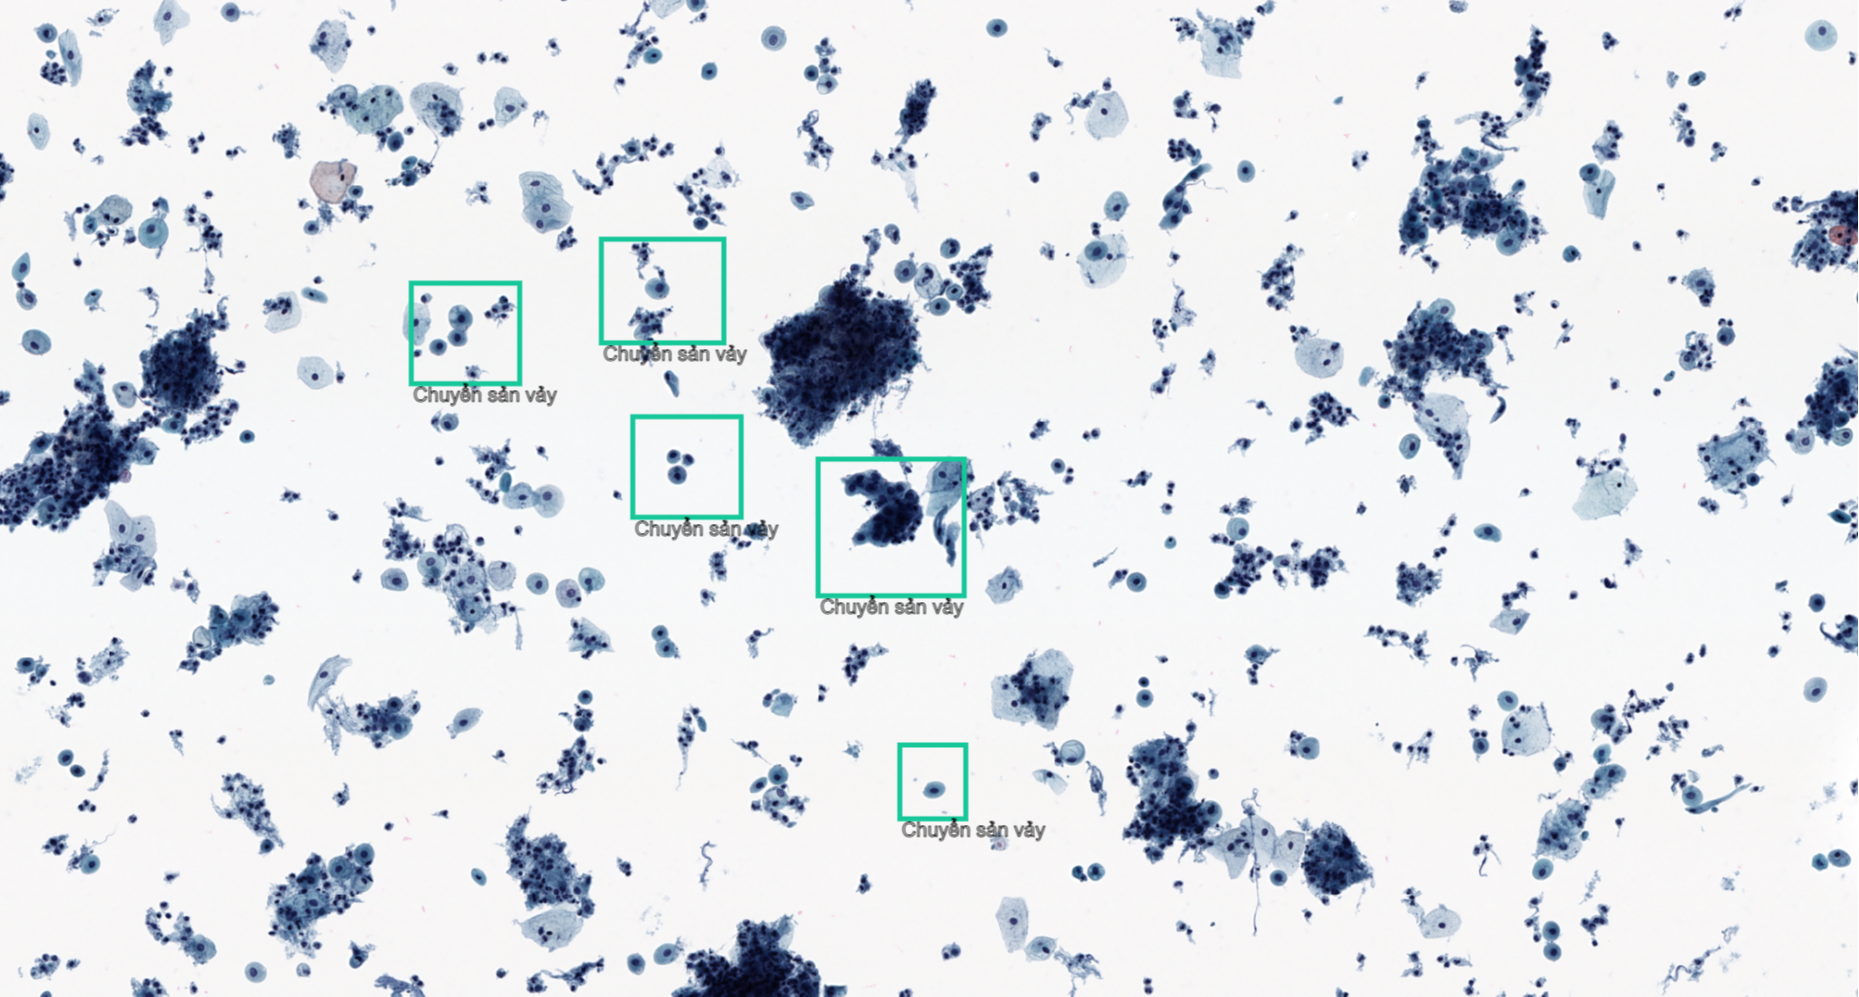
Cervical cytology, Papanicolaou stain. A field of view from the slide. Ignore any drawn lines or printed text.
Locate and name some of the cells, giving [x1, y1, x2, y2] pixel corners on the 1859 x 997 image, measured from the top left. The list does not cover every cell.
1. Squamous metaplasia: [412, 284, 520, 384]
2. Squamous metaplasia: [439, 692, 511, 758]
3. Squamous metaplasia: [602, 240, 724, 343]
4. Squamous metaplasia: [633, 417, 742, 518]
5. Squamous metaplasia: [819, 460, 965, 596]
6. Squamous metaplasia: [900, 746, 966, 819]
7. Squamous metaplasia: [1098, 546, 1175, 607]
8. Squamous metaplasia: [1379, 422, 1449, 488]
9. Squamous metaplasia: [1508, 827, 1596, 896]